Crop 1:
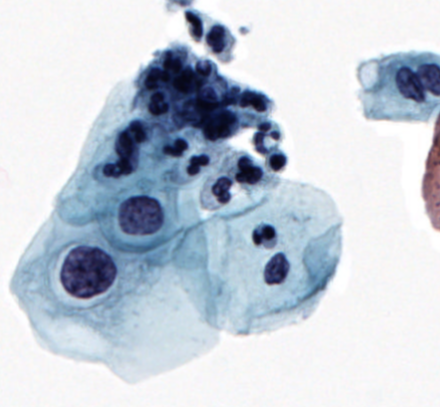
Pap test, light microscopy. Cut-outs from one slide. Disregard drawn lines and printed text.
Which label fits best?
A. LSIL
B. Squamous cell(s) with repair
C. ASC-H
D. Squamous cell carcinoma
A. LSIL
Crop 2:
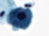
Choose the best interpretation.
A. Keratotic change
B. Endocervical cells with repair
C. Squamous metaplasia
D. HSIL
C. Squamous metaplasia
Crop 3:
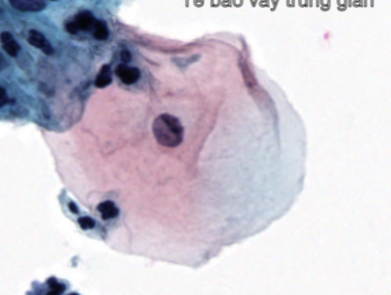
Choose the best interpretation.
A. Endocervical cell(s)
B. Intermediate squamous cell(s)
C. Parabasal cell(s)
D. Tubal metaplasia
B. Intermediate squamous cell(s)